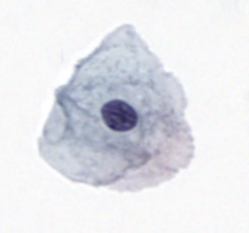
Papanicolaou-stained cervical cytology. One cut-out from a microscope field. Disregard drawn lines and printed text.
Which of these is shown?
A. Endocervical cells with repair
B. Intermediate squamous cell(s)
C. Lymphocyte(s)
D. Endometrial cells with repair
B. Intermediate squamous cell(s)